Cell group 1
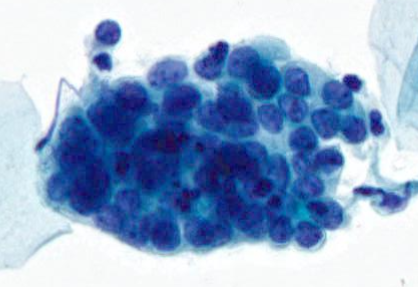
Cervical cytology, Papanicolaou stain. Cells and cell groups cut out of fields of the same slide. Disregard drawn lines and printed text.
Read as endocervical cell(s).
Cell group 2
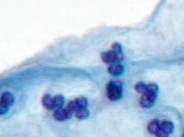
The finding here is neutrophil(s).